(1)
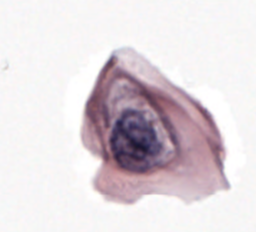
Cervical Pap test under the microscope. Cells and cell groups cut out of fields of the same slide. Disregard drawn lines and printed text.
ASC-US. Category: epithelial cell abnormality, squamous.
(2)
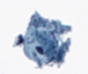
Interpretation: Gardnerella vaginalis.
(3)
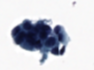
This shows ASC-US.
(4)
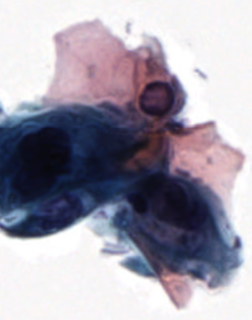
ASC-US.